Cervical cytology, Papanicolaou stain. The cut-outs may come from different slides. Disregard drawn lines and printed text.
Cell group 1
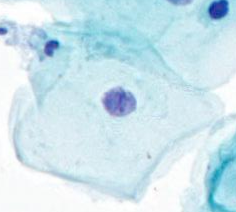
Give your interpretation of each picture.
Intermediate squamous cell(s). Category: normal cellular component.
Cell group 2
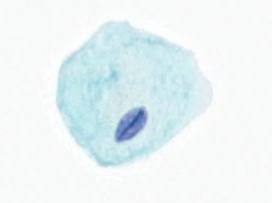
Seen here: intermediate squamous cell(s) (category: normal cellular component).